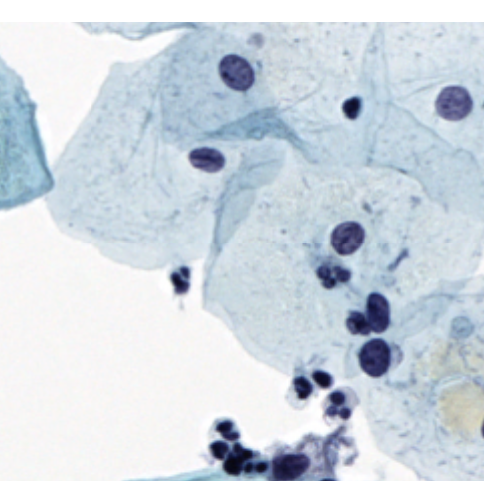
Pap test, light microscopy.
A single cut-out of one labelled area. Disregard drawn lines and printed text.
Seen here: intermediate squamous cell(s) (category: normal cellular component).